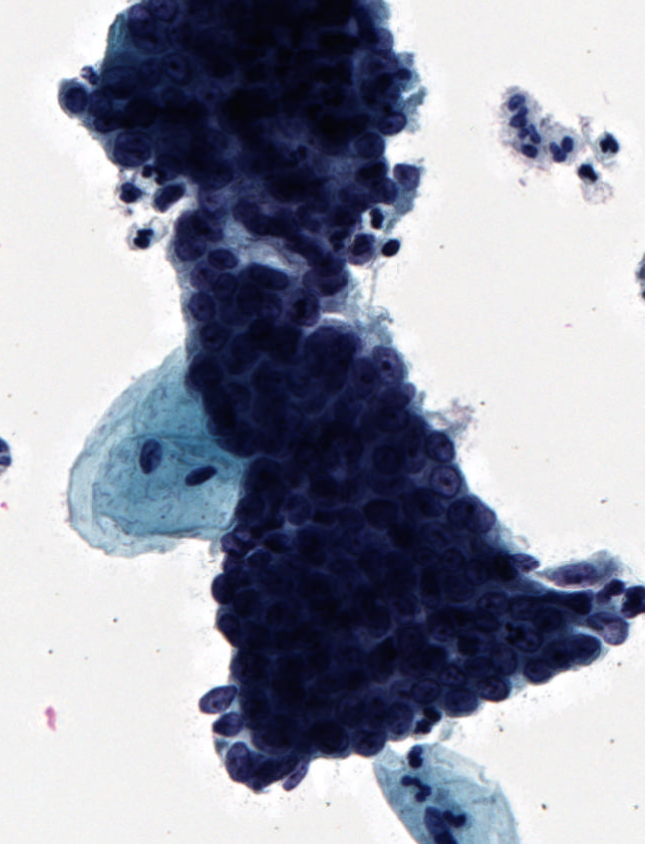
Cervical cytology, Papanicolaou stain.
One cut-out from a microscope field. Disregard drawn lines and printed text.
Finding: atypical glandular cells, favor neoplastic
Category: epithelial cell abnormality, glandular